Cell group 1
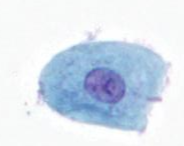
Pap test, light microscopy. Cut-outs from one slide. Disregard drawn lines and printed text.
Interpretation: squamous metaplasia.
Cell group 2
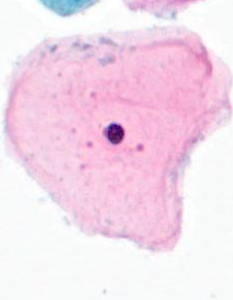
Superficial squamous cell(s).
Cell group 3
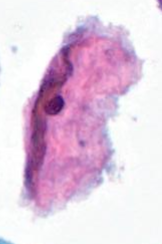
This shows superficial squamous cell(s).
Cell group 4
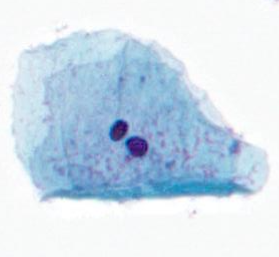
Superficial squamous cell(s).
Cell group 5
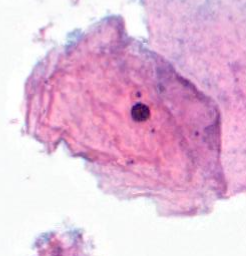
Superficial squamous cell(s).
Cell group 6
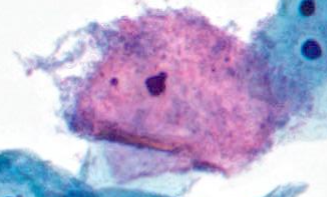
This shows shift in flora suggestive of bacterial vaginosis.